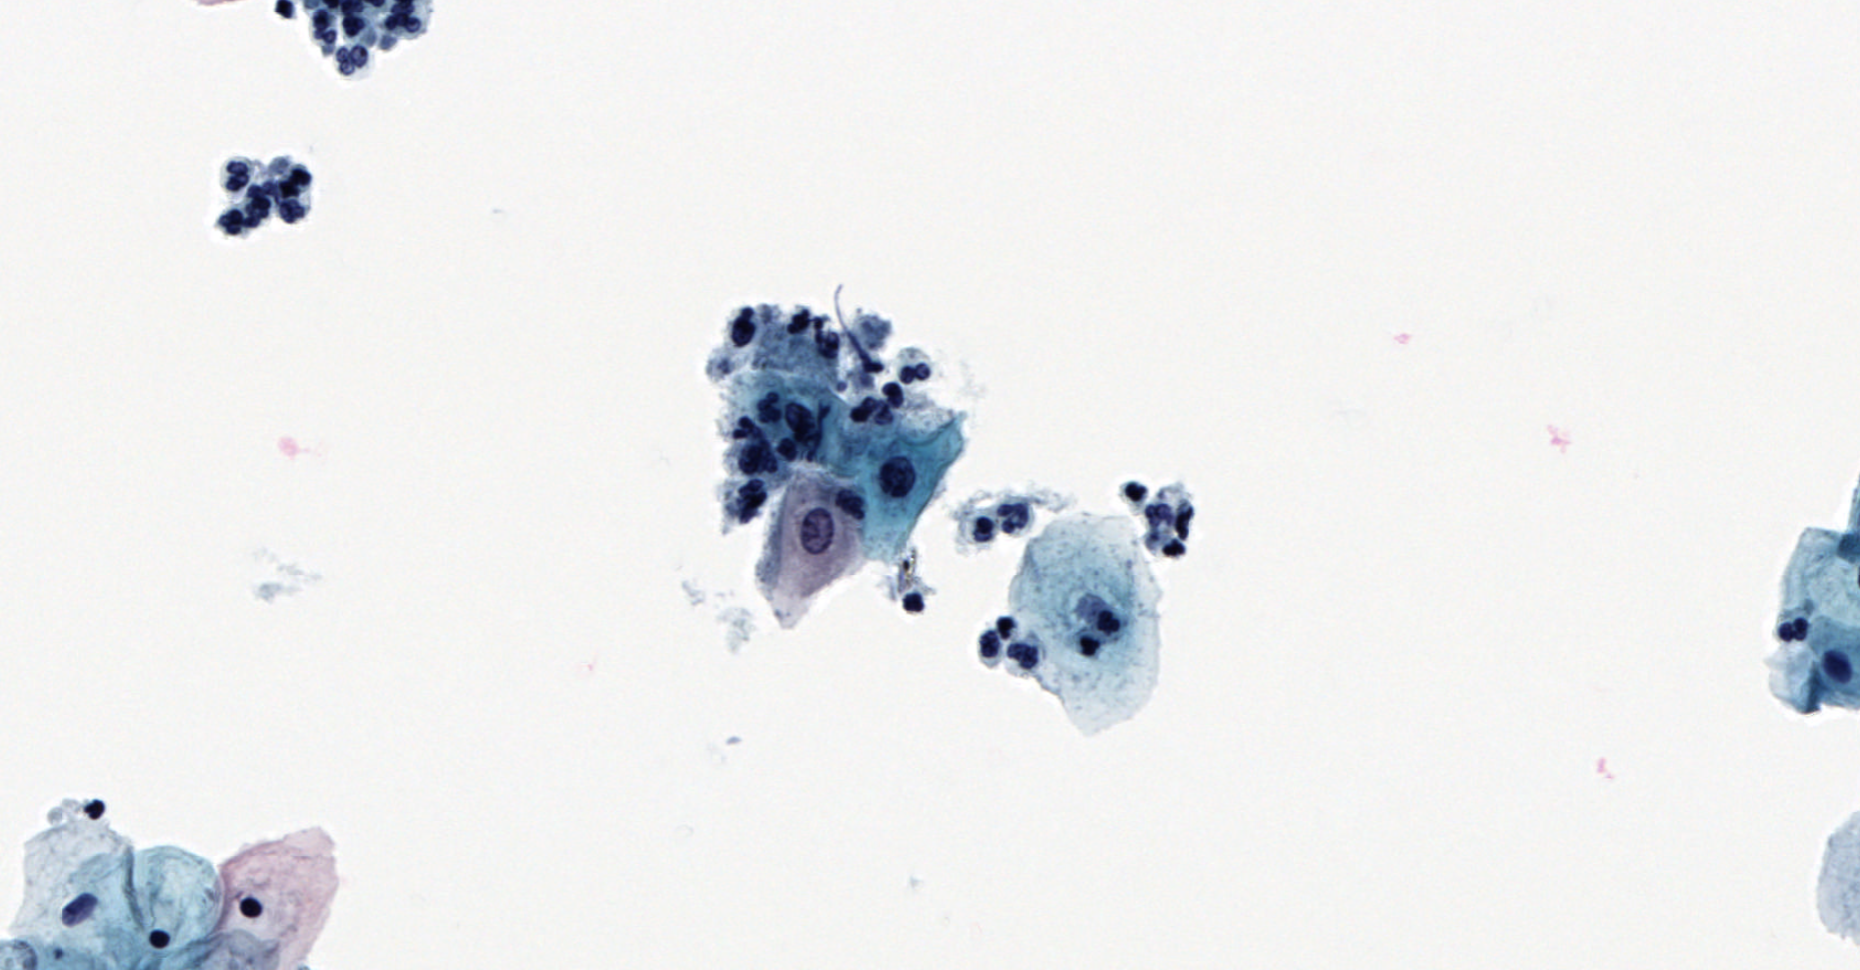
Pap test, light microscopy.
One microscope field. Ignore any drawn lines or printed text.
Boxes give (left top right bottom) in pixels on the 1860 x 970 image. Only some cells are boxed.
1. Intermediate squamous cell(s): (983 482 1294 790)